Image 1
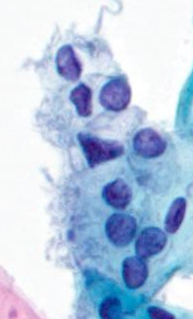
Gynecologic cytology (Pap test).
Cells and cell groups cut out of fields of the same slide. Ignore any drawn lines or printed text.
Read as endocervical glandular cell(s).
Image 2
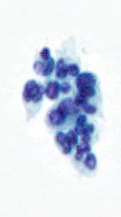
Read as neutrophil(s).
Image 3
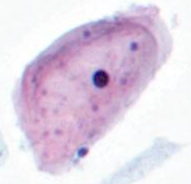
This shows superficial squamous cell(s).